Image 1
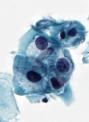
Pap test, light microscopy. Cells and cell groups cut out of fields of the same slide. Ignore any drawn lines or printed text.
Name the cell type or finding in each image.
This shows low-grade squamous intraepithelial lesion (LSIL).
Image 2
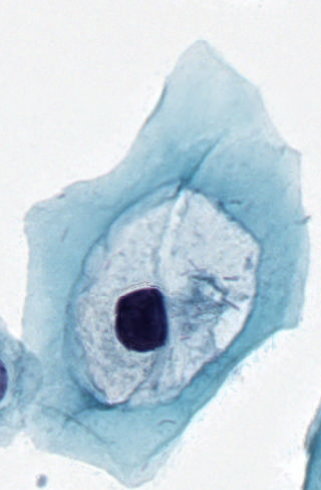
The finding here is low-grade squamous intraepithelial lesion (LSIL).
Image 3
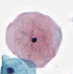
The finding here is superficial squamous cell(s).
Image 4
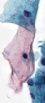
Interpretation: superficial squamous cell(s).
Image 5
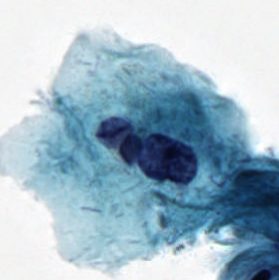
Low-grade squamous intraepithelial lesion (LSIL).
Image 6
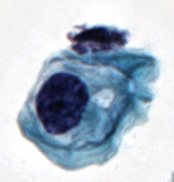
Low-grade squamous intraepithelial lesion (LSIL). Category: epithelial cell abnormality, squamous.